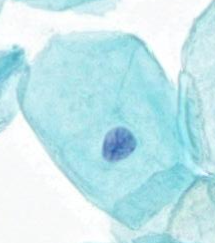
Cervical Pap test under the microscope.
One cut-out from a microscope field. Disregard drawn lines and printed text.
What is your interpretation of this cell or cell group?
Seen here: intermediate squamous cell(s) (category: normal cellular component).